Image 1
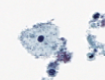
Gynecologic cytology (Pap test).
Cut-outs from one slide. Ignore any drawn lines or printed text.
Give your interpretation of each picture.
This shows intermediate squamous cell(s).
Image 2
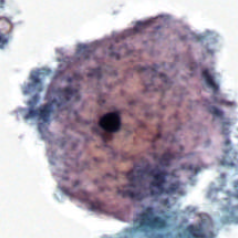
Superficial squamous cell(s).
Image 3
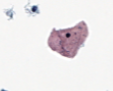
Read as superficial squamous cell(s).
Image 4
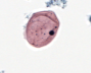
Superficial squamous cell(s). Category: normal cellular component.